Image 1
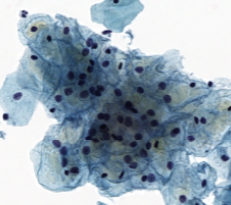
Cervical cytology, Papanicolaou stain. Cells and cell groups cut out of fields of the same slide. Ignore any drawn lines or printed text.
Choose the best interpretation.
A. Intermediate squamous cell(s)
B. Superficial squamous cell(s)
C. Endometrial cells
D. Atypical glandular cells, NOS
A. Intermediate squamous cell(s)
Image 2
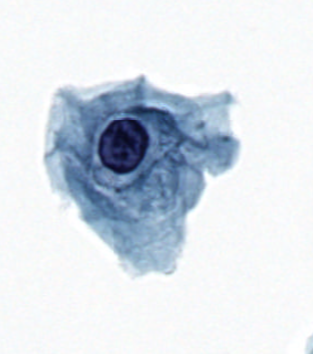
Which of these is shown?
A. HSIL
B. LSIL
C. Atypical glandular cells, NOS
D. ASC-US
B. LSIL